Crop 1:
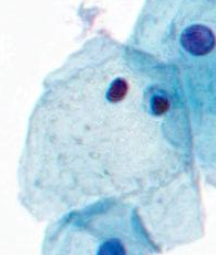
Papanicolaou-stained cervical cytology.
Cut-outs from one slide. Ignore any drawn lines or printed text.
Read as superficial squamous cell(s).
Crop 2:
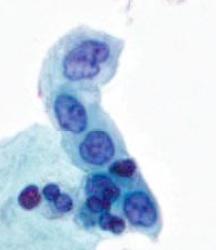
ASC-H.